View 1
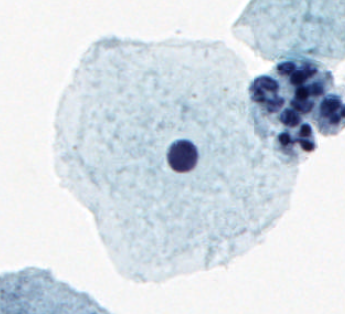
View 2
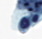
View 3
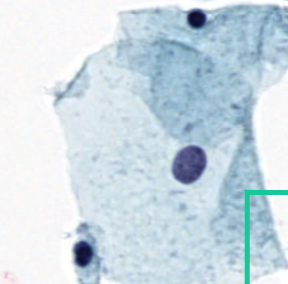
Cervical cytology, Papanicolaou stain.
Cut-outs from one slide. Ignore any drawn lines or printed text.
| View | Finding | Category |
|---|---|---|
| 1 | intermediate squamous cell(s) | normal cellular component |
| 2 | atypical squamous cells, cannot exclude HSIL (ASC-H) | epithelial cell abnormality, squamous |
| 3 | intermediate squamous cell(s) | normal cellular component |